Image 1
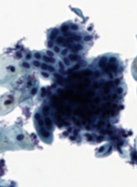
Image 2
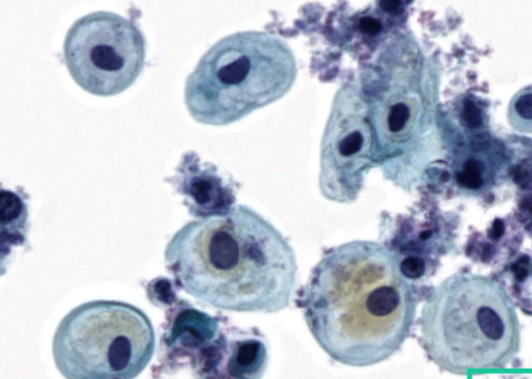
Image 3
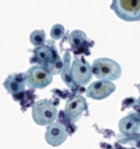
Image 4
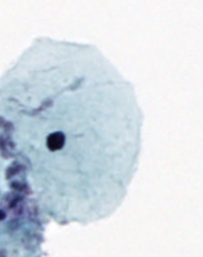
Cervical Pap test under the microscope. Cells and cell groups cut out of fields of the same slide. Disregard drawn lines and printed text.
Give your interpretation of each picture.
Image 1: atypical squamous cells, cannot exclude HSIL (ASC-H)
Image 2: parabasal cell(s)
Image 3: parabasal cell(s)
Image 4: superficial squamous cell(s)